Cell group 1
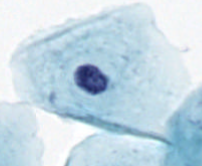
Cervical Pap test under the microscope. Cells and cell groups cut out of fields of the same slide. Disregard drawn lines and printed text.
Read as intermediate squamous cell(s).
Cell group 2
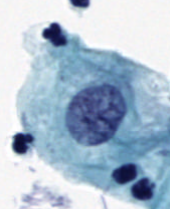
Seen here: squamous cell(s) with repair (category: non-neoplastic finding).
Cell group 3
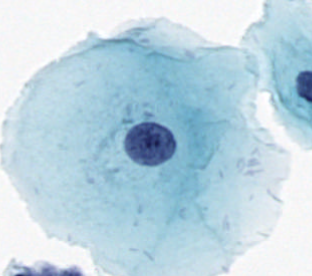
This shows intermediate squamous cell(s).
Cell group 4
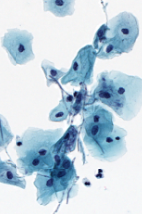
Fungal organisms morphologically consistent with Candida spp. Category: organism.
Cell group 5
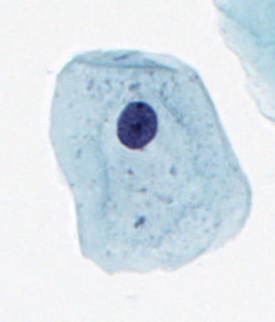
This shows intermediate squamous cell(s).